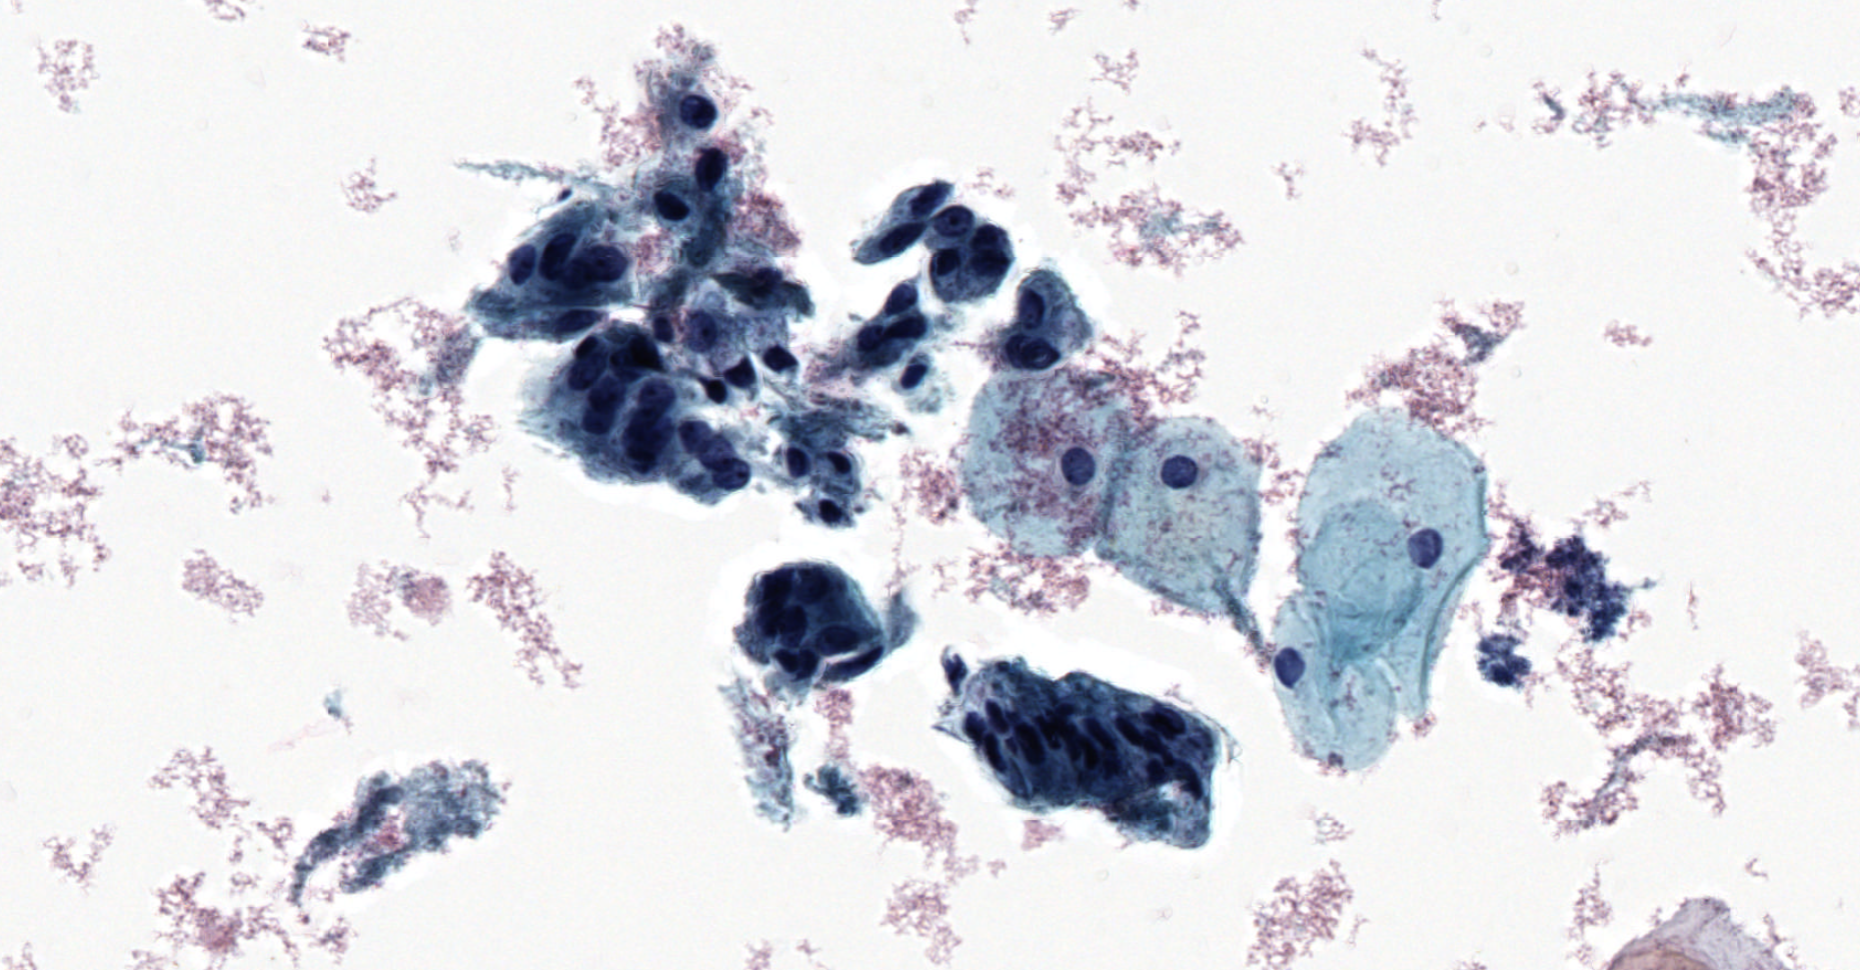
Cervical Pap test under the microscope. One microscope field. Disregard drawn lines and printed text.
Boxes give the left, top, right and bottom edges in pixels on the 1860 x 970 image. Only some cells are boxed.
- left=405, top=40, right=1066, bottom=526: atypical endocervical cells, favor neoplastic
- left=1073, top=383, right=1265, bottom=626: intermediate squamous cell(s)
- left=1269, top=424, right=1586, bottom=774: intermediate squamous cell(s)